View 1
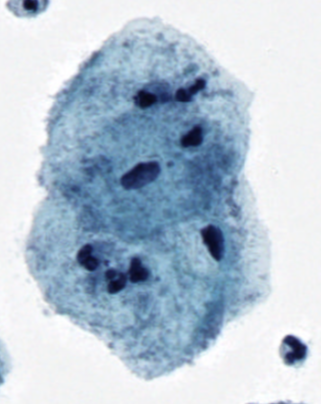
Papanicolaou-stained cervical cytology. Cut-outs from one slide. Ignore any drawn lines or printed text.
Read as superficial squamous cell(s).
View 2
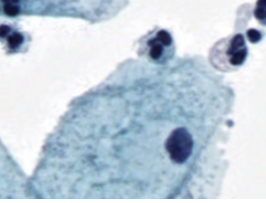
This shows intermediate squamous cell(s).
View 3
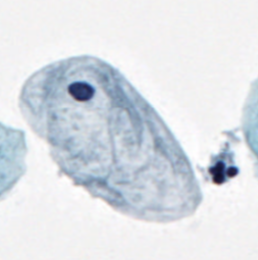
This shows superficial squamous cell(s).